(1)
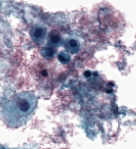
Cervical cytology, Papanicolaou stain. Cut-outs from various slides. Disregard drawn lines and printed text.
Squamous metaplasia.
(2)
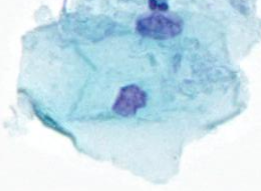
Intermediate squamous cell(s). Category: normal cellular component.
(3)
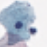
Read as intermediate squamous cell(s).
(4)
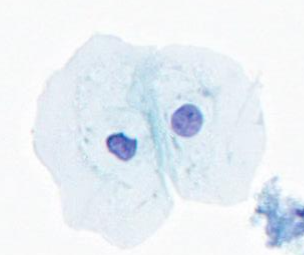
Read as intermediate squamous cell(s).
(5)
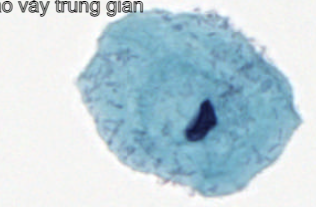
Intermediate squamous cell(s).